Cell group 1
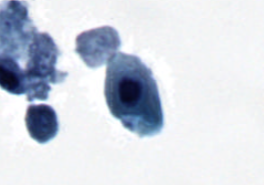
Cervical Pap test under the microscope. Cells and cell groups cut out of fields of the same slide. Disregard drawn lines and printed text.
Parabasal cell(s).
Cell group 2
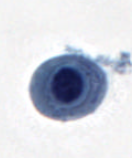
Seen here: parabasal cell(s) (category: normal cellular component).
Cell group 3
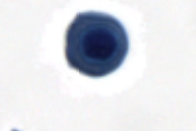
This shows basal cell(s).
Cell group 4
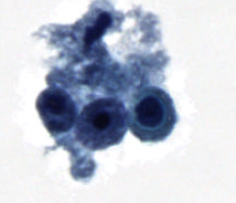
The finding here is basal cell(s).
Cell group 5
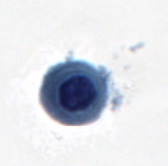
Interpretation: parabasal cell(s).